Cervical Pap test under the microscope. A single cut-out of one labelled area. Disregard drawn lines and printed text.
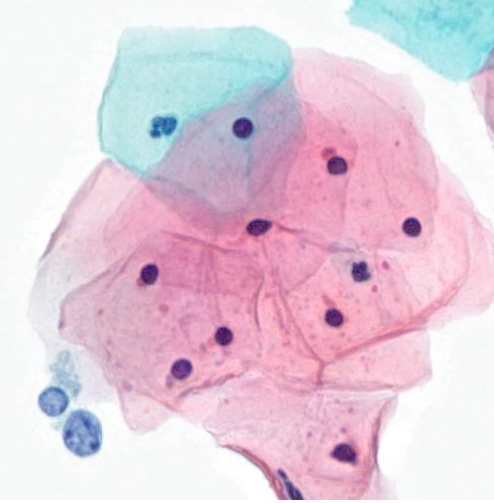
Finding: superficial squamous cell(s)
Category: normal cellular component